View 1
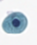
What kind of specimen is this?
Papanicolaou-stained cervical cytology.
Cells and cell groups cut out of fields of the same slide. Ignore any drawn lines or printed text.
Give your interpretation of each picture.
Parabasal cell(s).
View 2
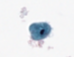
Interpretation: parabasal cell(s).
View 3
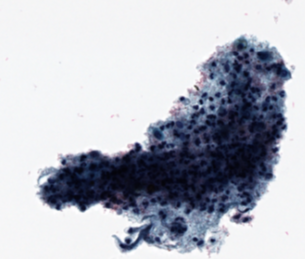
Read as polymorphonuclear neutrophil(s).
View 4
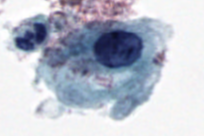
Parabasal cell(s). Category: normal cellular component.
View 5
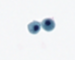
This shows basal cell(s).
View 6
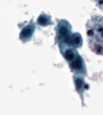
Squamous metaplasia. Category: non-neoplastic finding.